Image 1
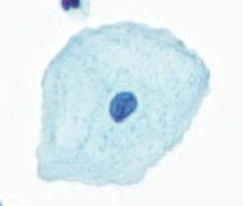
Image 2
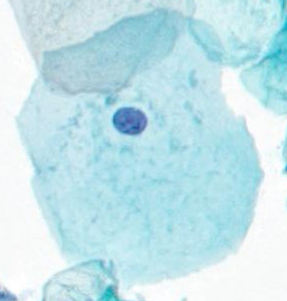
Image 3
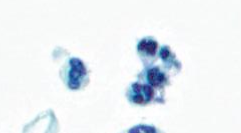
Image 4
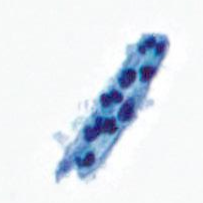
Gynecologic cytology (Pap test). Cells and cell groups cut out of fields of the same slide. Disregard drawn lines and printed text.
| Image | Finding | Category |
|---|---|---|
| 1 | intermediate squamous cell(s) | normal cellular component |
| 2 | intermediate squamous cell(s) | normal cellular component |
| 3 | neutrophil(s) | - |
| 4 | neutrophil(s) | - |